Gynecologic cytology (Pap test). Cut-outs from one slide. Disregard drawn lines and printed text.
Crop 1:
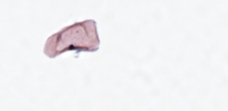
Finding: superficial squamous cell(s)
Category: normal cellular component
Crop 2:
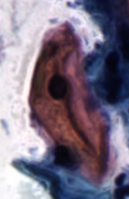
Finding: superficial squamous cell(s)
Category: normal cellular component
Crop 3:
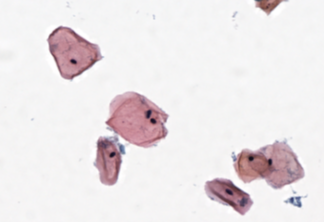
Finding: superficial squamous cell(s)
Category: normal cellular component
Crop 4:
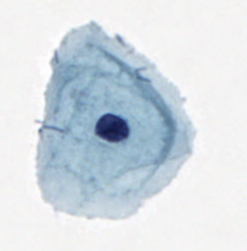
Finding: intermediate squamous cell(s)
Category: normal cellular component
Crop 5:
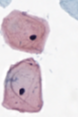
Finding: superficial squamous cell(s)
Category: normal cellular component
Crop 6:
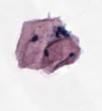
Finding: superficial squamous cell(s)
Category: normal cellular component
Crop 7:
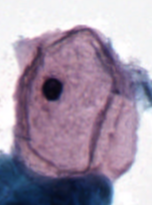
Finding: superficial squamous cell(s)
Category: normal cellular component
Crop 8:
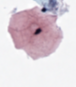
Finding: superficial squamous cell(s)
Category: normal cellular component